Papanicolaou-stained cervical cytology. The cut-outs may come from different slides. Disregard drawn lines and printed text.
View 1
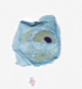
{"finding": "intermediate squamous cell(s)", "category": "normal cellular component"}
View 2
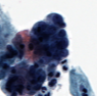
{"finding": "squamous cell(s) with repair", "category": "non-neoplastic finding"}